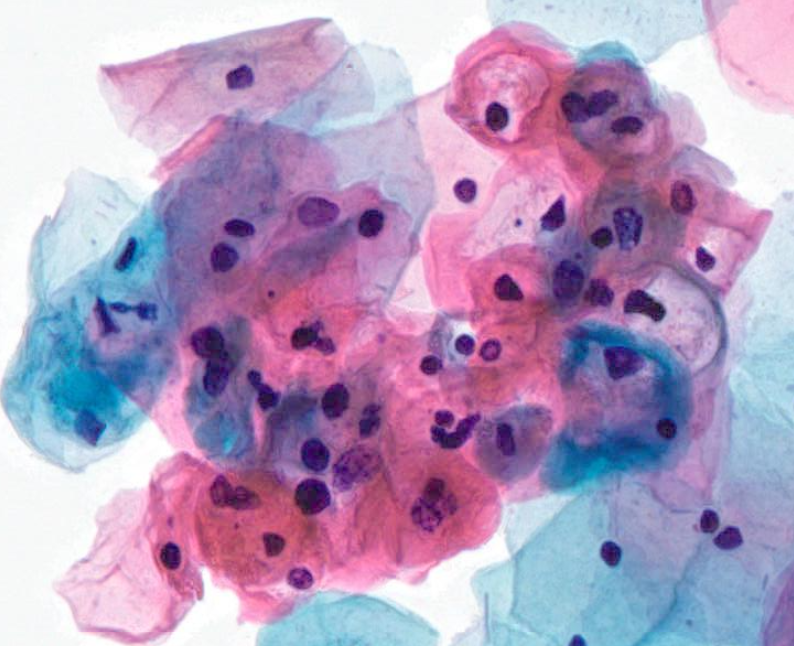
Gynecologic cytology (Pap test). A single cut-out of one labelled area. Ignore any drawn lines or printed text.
Seen here: LSIL (category: epithelial cell abnormality, squamous).